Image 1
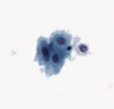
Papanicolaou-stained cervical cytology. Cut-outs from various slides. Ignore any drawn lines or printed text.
Interpretation: parabasal cell(s).
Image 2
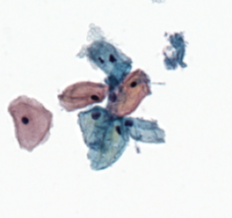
Superficial squamous cell(s).
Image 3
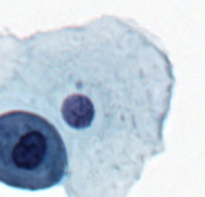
Intermediate squamous cell(s).
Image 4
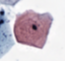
This shows superficial squamous cell(s).
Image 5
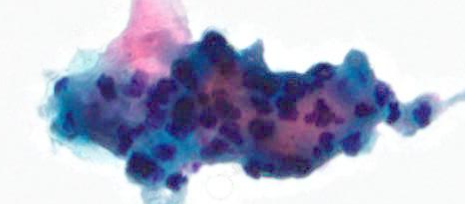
The finding here is polymorphonuclear neutrophil(s).
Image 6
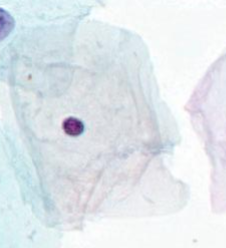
Interpretation: superficial squamous cell(s).
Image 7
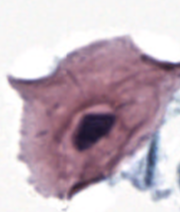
Interpretation: superficial squamous cell(s).
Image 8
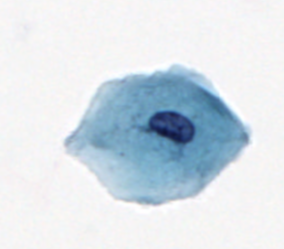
Seen here: intermediate squamous cell(s) (category: normal cellular component).